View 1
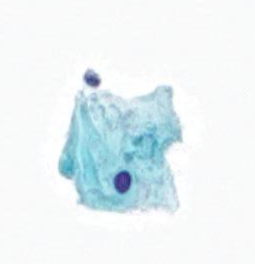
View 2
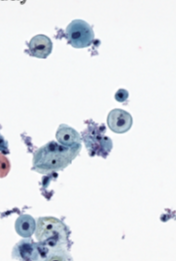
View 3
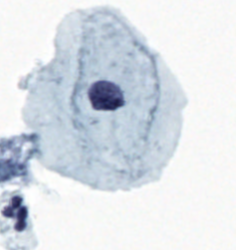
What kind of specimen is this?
Cervical cytology, Papanicolaou stain.
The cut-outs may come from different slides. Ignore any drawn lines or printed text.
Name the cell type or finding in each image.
View 1: intermediate squamous cell(s)
View 2: parabasal cell(s)
View 3: intermediate squamous cell(s)